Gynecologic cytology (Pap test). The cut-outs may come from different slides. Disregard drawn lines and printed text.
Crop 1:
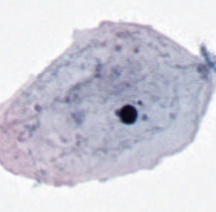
Superficial squamous cell(s). Category: normal cellular component.
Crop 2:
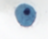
This shows parabasal cell(s).
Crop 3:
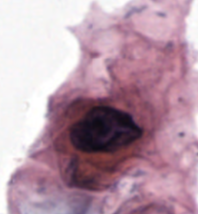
Low-grade squamous intraepithelial lesion (LSIL). Category: epithelial cell abnormality, squamous.